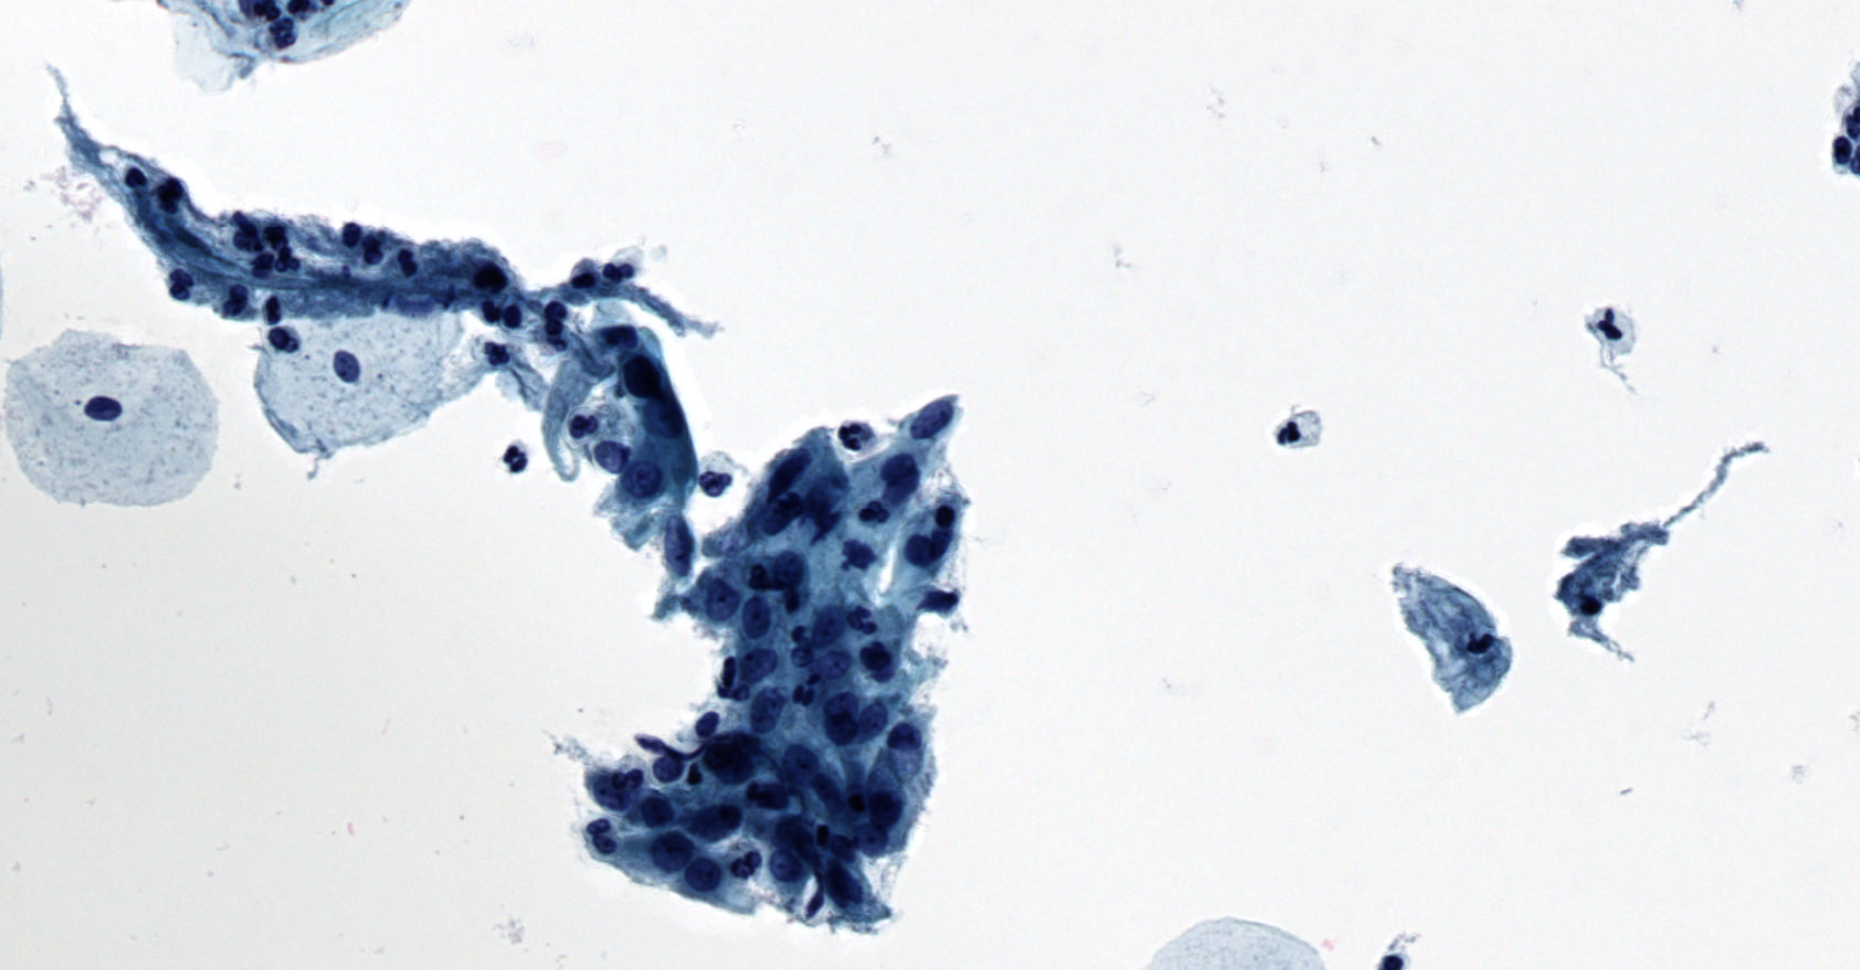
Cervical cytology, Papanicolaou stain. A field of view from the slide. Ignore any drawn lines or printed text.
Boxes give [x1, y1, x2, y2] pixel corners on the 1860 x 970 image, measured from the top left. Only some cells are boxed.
1. Polymorphonuclear neutrophil(s): [1549, 274, 1687, 388]